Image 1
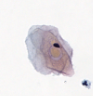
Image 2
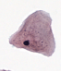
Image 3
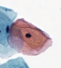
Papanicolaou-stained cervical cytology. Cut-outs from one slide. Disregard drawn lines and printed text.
Image 1: superficial squamous cell(s)
Image 2: superficial squamous cell(s)
Image 3: superficial squamous cell(s)